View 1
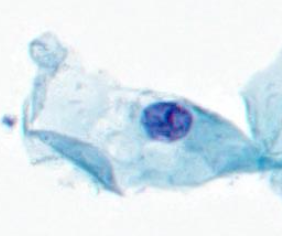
Cervical Pap test under the microscope.
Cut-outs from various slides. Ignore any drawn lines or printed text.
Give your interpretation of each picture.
Intermediate squamous cell(s). Category: normal cellular component.
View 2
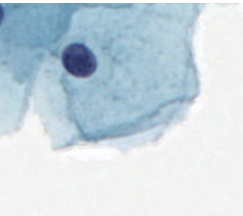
Interpretation: intermediate squamous cell(s).
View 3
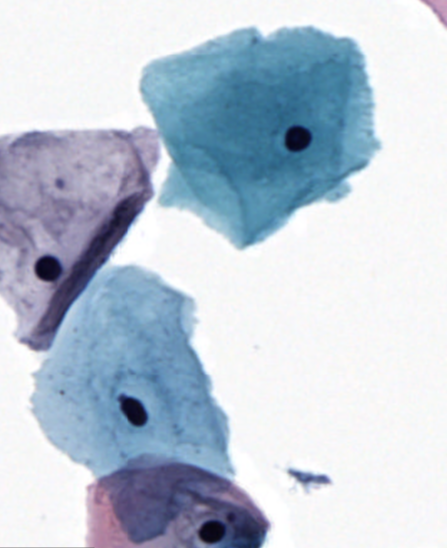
Superficial squamous cell(s).
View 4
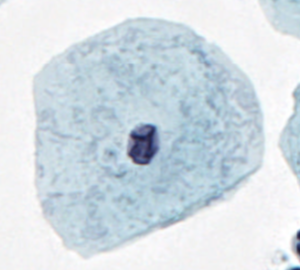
The finding here is intermediate squamous cell(s).
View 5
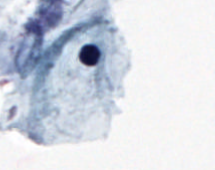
Intermediate squamous cell(s).